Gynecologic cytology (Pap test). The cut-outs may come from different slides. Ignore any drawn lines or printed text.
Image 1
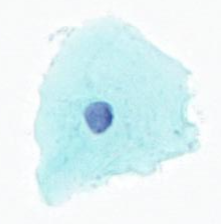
Interpretation: intermediate squamous cell(s).
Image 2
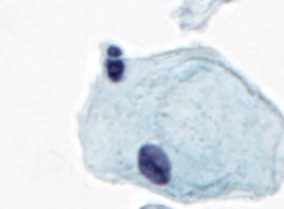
Seen here: intermediate squamous cell(s) (category: normal cellular component).
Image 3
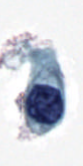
Interpretation: endocervical glandular cell(s).
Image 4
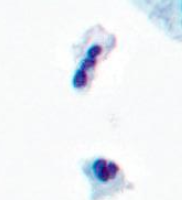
Read as polymorphonuclear neutrophil(s).
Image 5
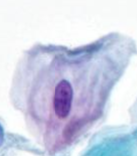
Interpretation: atypical squamous cells of undetermined significance (ASC-US).
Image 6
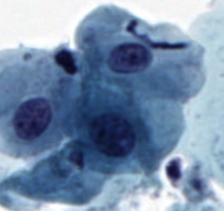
Seen here: atypical squamous cells of undetermined significance (ASC-US) (category: epithelial cell abnormality, squamous).